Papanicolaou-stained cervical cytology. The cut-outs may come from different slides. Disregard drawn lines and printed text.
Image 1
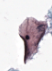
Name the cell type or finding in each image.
The finding here is superficial squamous cell(s).
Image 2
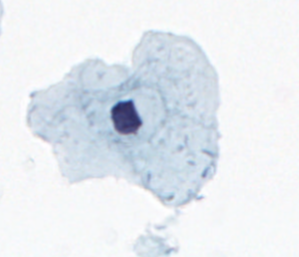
Read as intermediate squamous cell(s).
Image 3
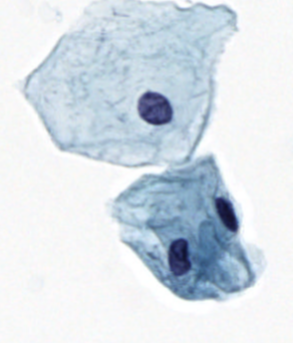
Intermediate squamous cell(s).
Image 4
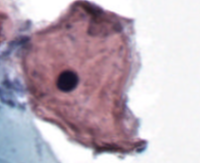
Superficial squamous cell(s).
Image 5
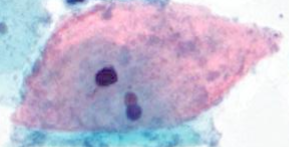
Read as superficial squamous cell(s).